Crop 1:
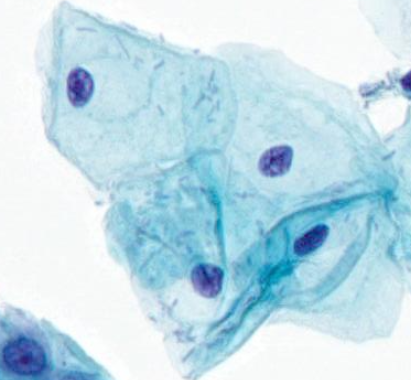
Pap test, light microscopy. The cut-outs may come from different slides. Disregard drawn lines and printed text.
This shows superficial squamous cell(s).
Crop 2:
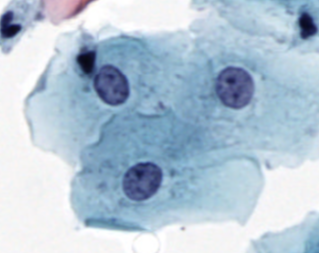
The finding here is intermediate squamous cell(s).
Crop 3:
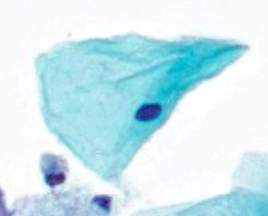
The finding here is superficial squamous cell(s).
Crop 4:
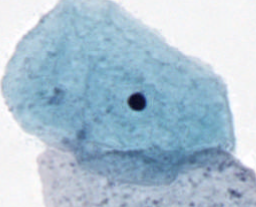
The finding here is superficial squamous cell(s).
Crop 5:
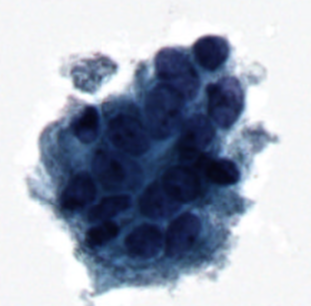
Endocervical cell(s). Category: normal cellular component.